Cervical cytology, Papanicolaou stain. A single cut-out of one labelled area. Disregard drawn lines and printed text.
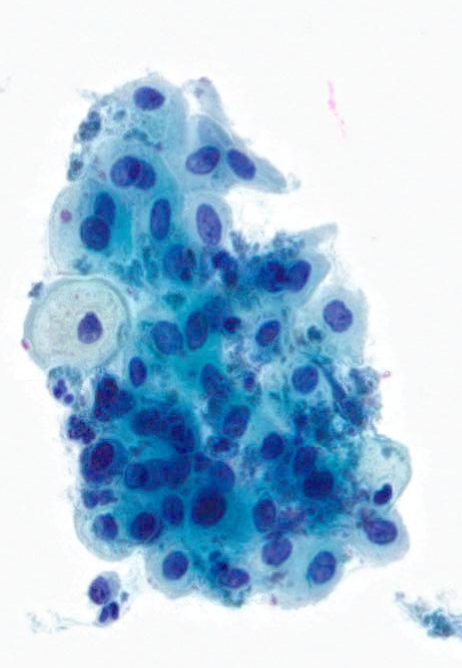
This shows squamous metaplasia.